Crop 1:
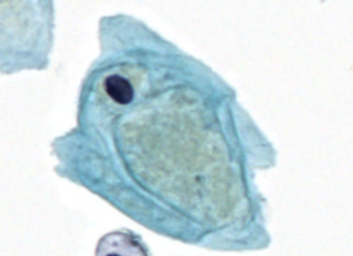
Pap test, light microscopy.
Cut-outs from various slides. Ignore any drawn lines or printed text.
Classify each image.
Read as intermediate squamous cell(s).
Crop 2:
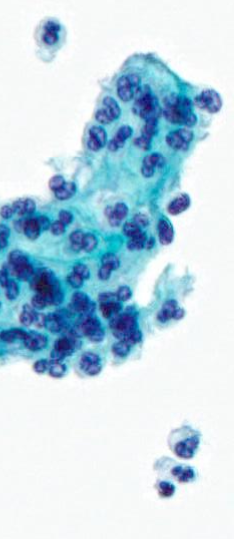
Read as polymorphonuclear neutrophil(s).
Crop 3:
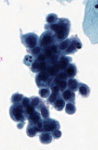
The finding here is high-grade squamous intraepithelial lesion (HSIL).
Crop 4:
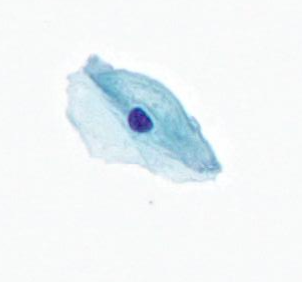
Interpretation: intermediate squamous cell(s).
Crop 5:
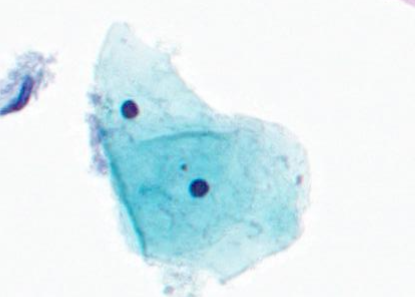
Interpretation: superficial squamous cell(s).